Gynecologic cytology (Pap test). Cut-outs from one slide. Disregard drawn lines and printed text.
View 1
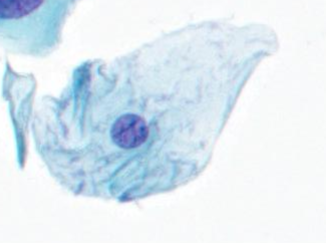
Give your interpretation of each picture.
This shows atypical squamous cells of undetermined significance (ASC-US).
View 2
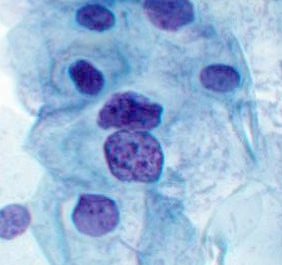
Read as LSIL.
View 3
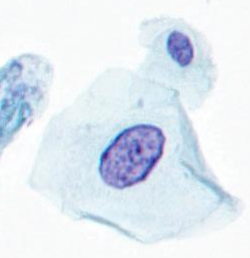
Seen here: LSIL (category: epithelial cell abnormality, squamous).
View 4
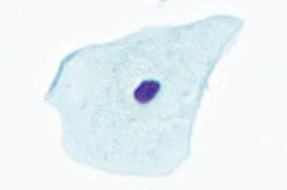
Interpretation: atypical squamous cells of undetermined significance (ASC-US).